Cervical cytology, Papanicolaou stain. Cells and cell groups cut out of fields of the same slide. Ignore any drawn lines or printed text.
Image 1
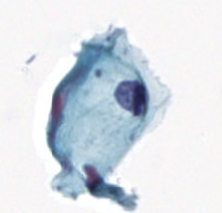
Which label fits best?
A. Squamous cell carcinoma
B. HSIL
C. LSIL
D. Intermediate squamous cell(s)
D. Intermediate squamous cell(s)
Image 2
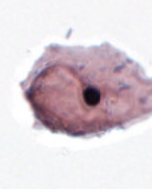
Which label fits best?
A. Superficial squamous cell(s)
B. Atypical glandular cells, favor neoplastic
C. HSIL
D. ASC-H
A. Superficial squamous cell(s)
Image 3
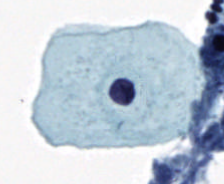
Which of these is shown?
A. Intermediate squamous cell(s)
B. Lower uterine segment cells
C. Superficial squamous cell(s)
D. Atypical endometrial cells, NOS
C. Superficial squamous cell(s)